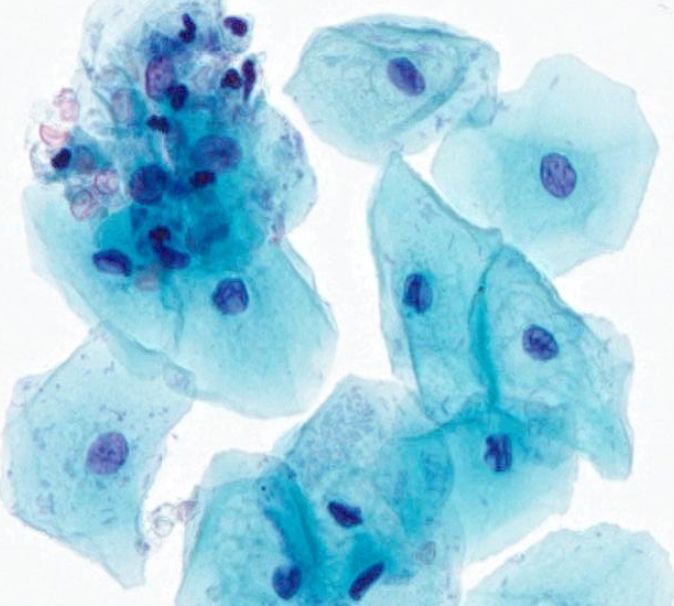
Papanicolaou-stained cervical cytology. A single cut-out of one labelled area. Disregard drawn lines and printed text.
This shows intermediate squamous cell(s).